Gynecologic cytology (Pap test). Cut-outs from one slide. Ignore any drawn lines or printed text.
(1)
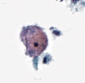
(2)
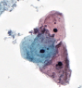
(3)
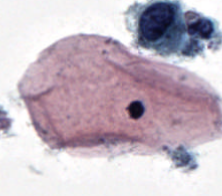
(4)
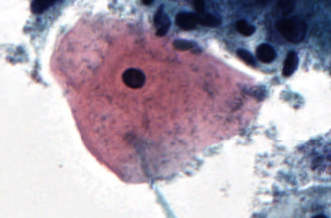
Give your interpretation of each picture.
Image 1: Gardnerella vaginalis (shift in flora suggestive of bacterial vaginosis)
Image 2: superficial squamous cell(s)
Image 3: superficial squamous cell(s)
Image 4: superficial squamous cell(s)